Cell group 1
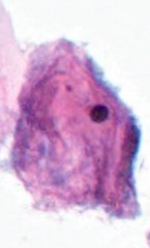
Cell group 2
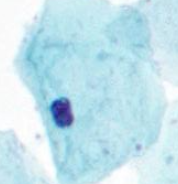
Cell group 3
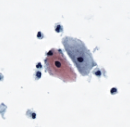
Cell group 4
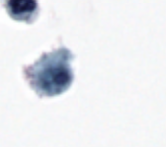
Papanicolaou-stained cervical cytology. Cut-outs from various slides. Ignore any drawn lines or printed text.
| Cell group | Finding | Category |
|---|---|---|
| 1 | superficial squamous cell(s) | normal cellular component |
| 2 | superficial squamous cell(s) | normal cellular component |
| 3 | squamous cell(s) with a perinuclear halo | - |
| 4 | Trichomonas vaginalis | organism |